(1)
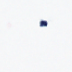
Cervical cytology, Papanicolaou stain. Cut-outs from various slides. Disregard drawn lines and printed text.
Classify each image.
Polymorphonuclear neutrophil(s).
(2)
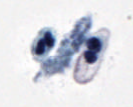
This shows polymorphonuclear neutrophil(s).
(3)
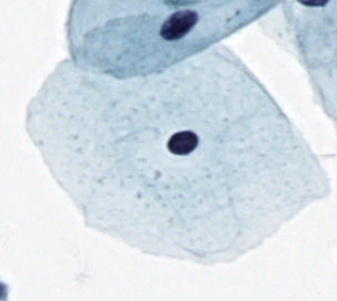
Intermediate squamous cell(s). Category: normal cellular component.